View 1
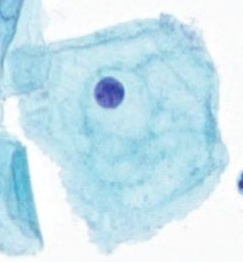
Cervical cytology, Papanicolaou stain.
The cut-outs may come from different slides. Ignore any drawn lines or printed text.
The finding here is intermediate squamous cell(s).
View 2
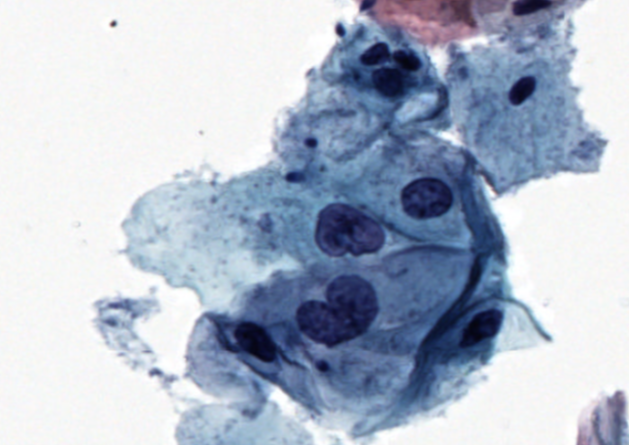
Seen here: low-grade squamous intraepithelial lesion (LSIL) (category: epithelial cell abnormality, squamous).
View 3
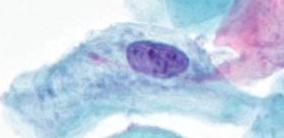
This shows atypical squamous cells of undetermined significance (ASC-US).
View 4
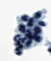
Interpretation: neutrophil(s).
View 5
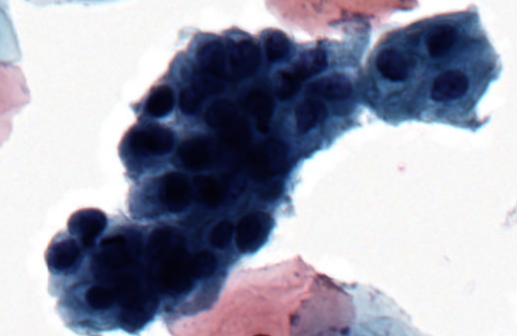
Read as HSIL.